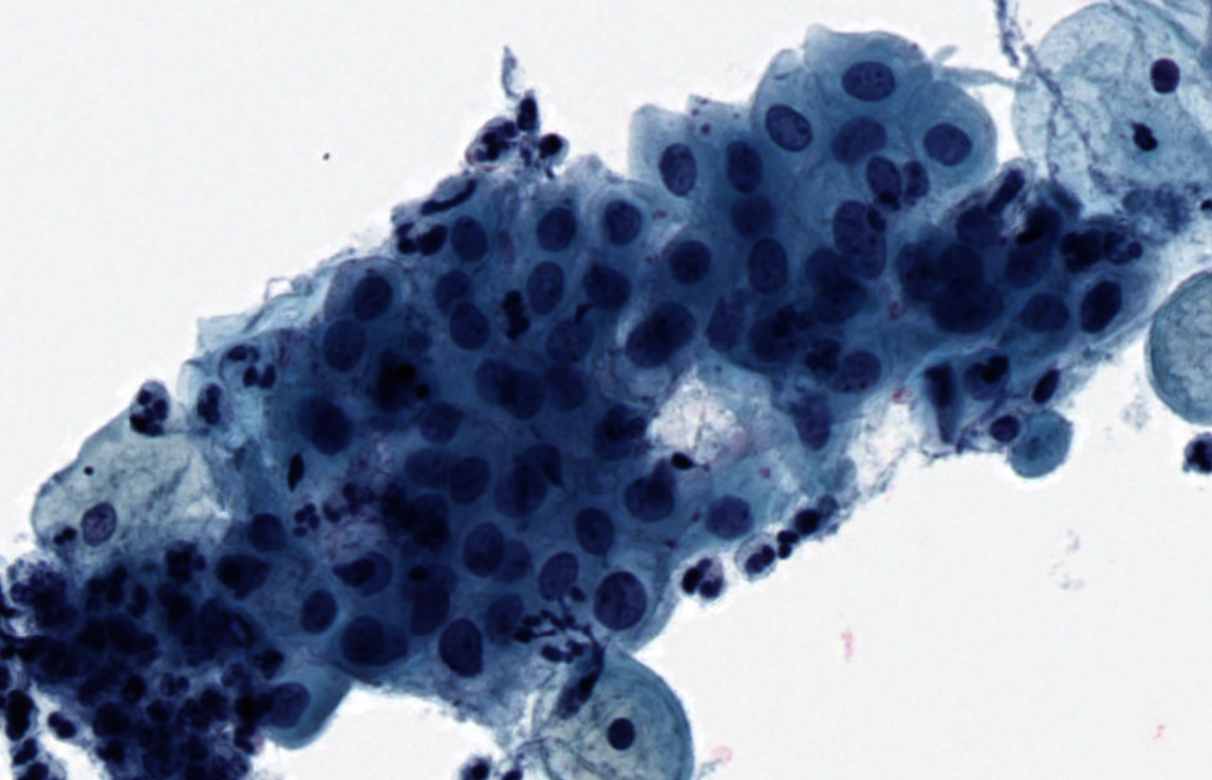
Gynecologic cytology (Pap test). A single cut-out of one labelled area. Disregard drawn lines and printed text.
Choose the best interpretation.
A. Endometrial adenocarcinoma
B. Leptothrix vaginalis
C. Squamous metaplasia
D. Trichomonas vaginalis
C. Squamous metaplasia